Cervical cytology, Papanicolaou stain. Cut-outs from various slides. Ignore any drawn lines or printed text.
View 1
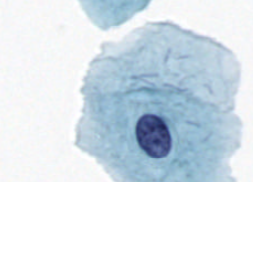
Read as intermediate squamous cell(s).
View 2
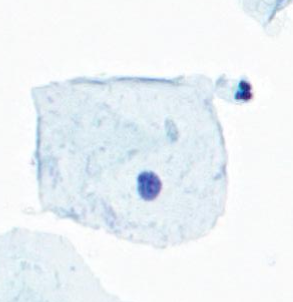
Intermediate squamous cell(s). Category: normal cellular component.
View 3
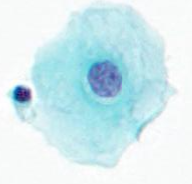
This shows intermediate squamous cell(s).
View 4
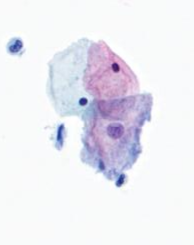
Superficial squamous cell(s).
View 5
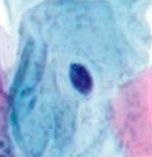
Interpretation: superficial squamous cell(s).
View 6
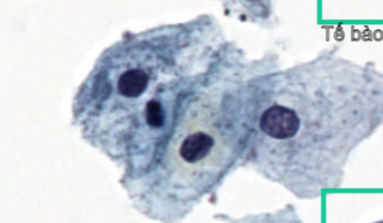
Interpretation: squamous cell(s) with a perinuclear halo.
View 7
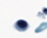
This shows ASC-H.
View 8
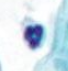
Polymorphonuclear neutrophil(s).